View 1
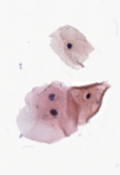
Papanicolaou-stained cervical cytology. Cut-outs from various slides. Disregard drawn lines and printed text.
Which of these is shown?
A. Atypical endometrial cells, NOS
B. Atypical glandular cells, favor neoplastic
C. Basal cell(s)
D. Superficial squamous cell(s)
D. Superficial squamous cell(s)
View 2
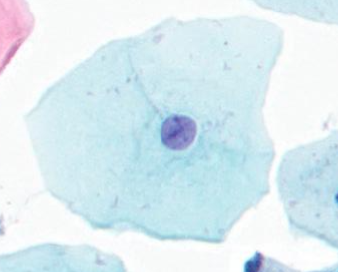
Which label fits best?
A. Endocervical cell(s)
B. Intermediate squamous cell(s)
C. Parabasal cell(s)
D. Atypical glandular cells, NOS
B. Intermediate squamous cell(s)
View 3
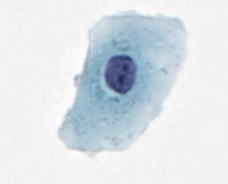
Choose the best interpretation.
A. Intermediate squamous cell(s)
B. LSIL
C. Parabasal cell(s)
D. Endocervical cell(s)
A. Intermediate squamous cell(s)